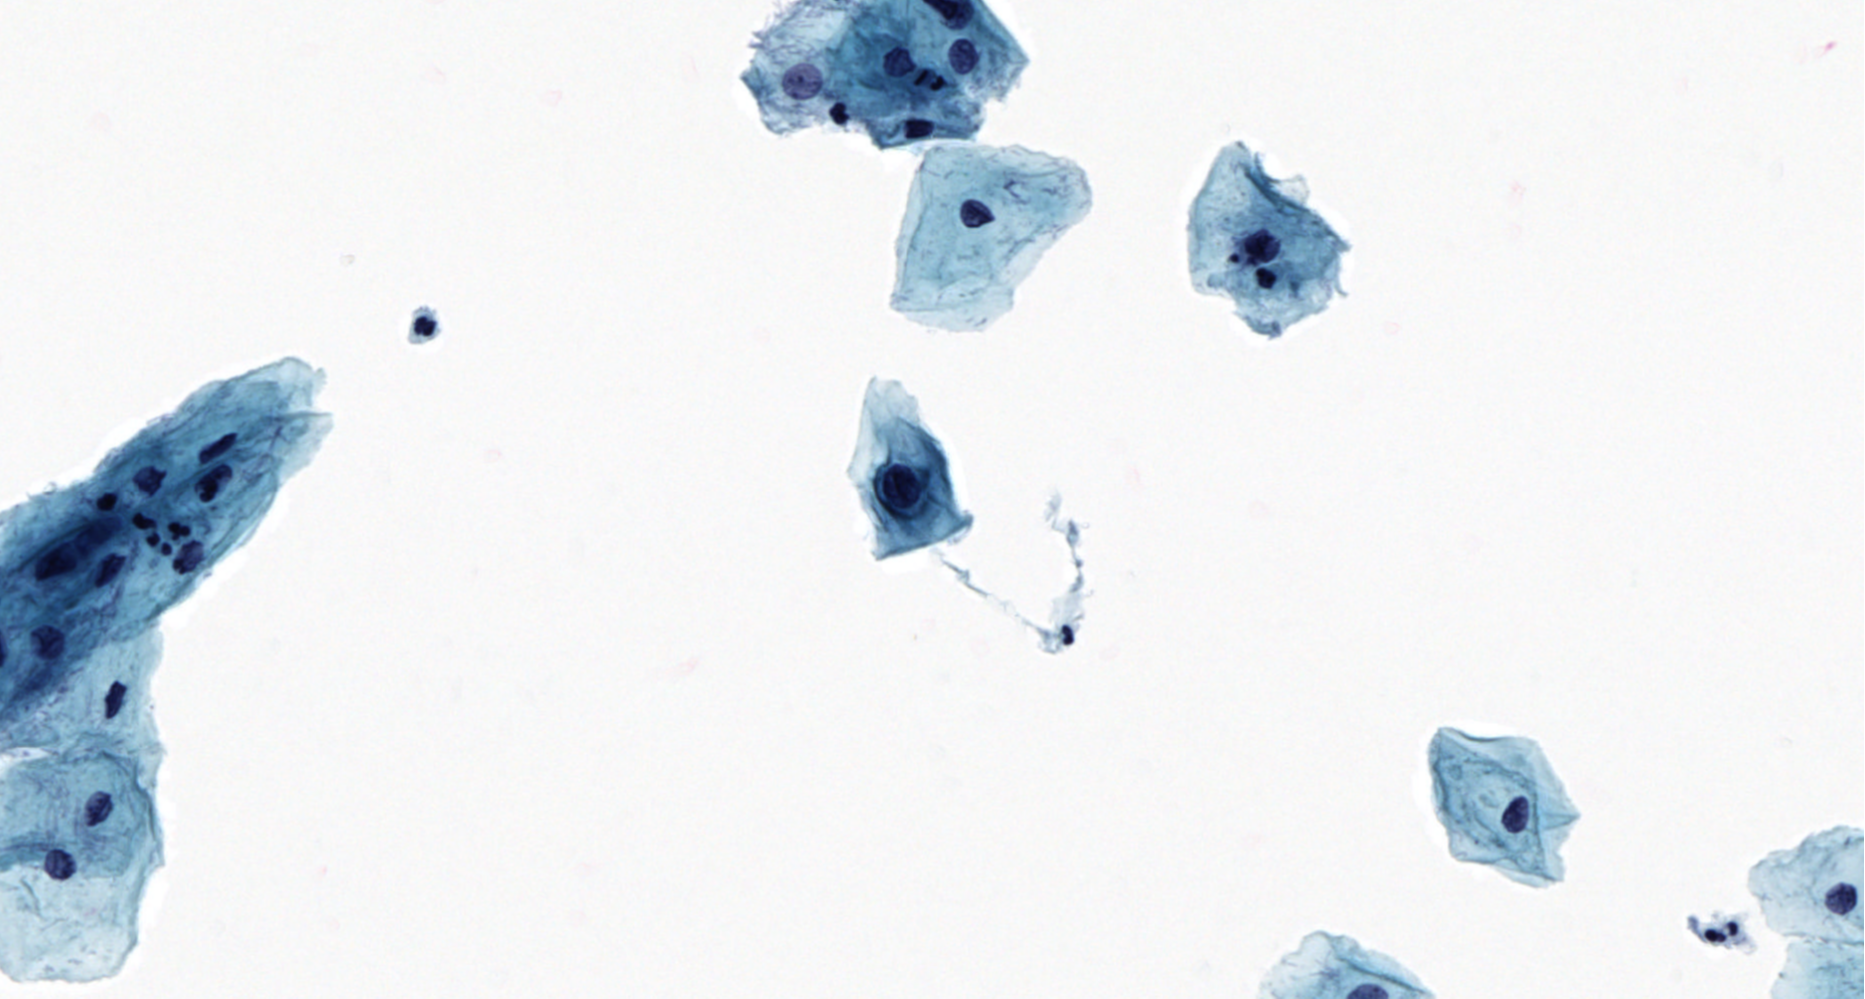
Pap test, light microscopy.
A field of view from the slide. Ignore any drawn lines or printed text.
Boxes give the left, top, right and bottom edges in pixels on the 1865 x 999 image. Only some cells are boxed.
1. Intermediate squamous cell(s): left=0, top=323, right=425, bottom=999
2. Intermediate squamous cell(s): left=732, top=0, right=1128, bottom=323
3. Intermediate squamous cell(s): left=776, top=345, right=1025, bottom=634
4. Intermediate squamous cell(s): left=1144, top=121, right=1383, bottom=373
5. Intermediate squamous cell(s): left=1383, top=711, right=1602, bottom=921
6. Intermediate squamous cell(s): left=1742, top=759, right=1865, bottom=999